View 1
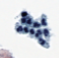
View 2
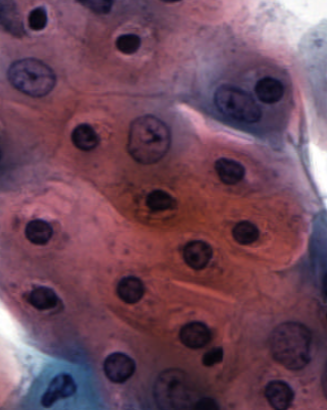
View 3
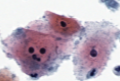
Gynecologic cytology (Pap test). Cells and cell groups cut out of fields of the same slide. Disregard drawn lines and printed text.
View 1: polymorphonuclear neutrophil(s)
View 2: keratotic change
View 3: Gardnerella vaginalis (shift in flora suggestive of bacterial vaginosis)